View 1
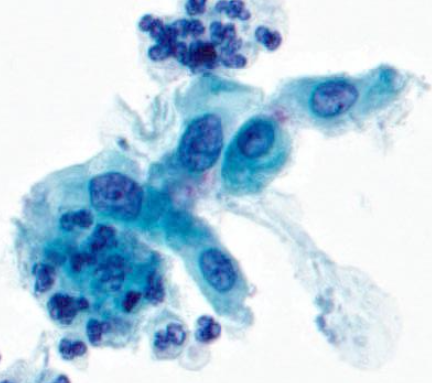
Papanicolaou-stained cervical cytology.
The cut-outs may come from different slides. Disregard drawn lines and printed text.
Read as ASC-H.
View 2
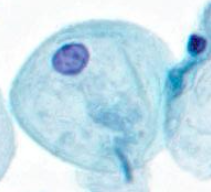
Intermediate squamous cell(s). Category: normal cellular component.
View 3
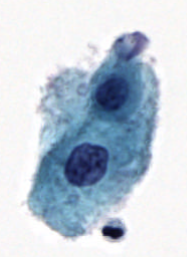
LSIL.
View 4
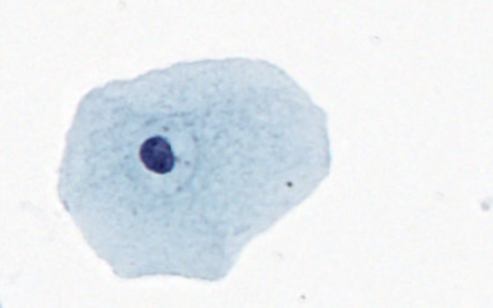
Intermediate squamous cell(s). Category: normal cellular component.
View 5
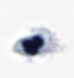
Interpretation: neutrophil(s).
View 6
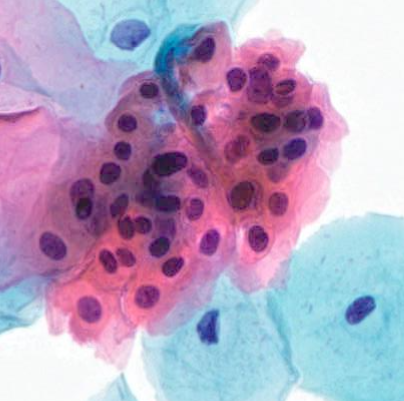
The finding here is atypical squamous cells of undetermined significance (ASC-US).
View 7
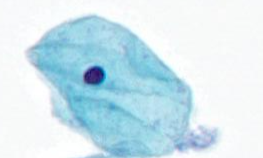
Interpretation: superficial squamous cell(s).
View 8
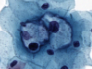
The finding here is LSIL.